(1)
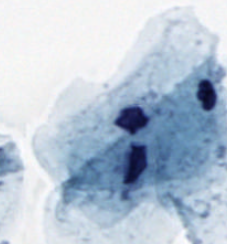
Gynecologic cytology (Pap test).
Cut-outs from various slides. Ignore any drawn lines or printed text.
Finding: superficial squamous cell(s)
Category: normal cellular component
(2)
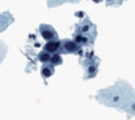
Finding: atypical squamous cells, cannot exclude HSIL (ASC-H)
Category: epithelial cell abnormality, squamous
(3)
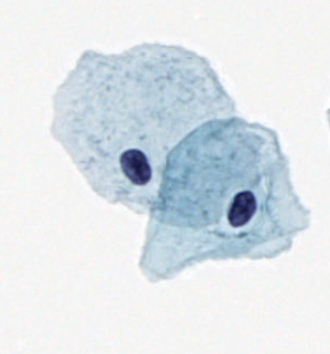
Finding: intermediate squamous cell(s)
Category: normal cellular component
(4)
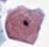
Finding: superficial squamous cell(s)
Category: normal cellular component
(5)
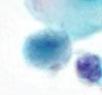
Finding: Trichomonas vaginalis
Category: organism
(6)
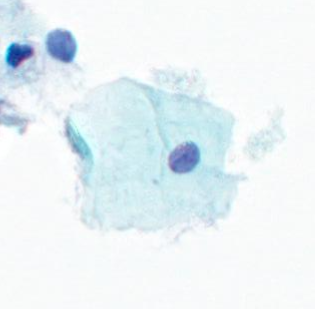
Finding: intermediate squamous cell(s)
Category: normal cellular component